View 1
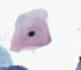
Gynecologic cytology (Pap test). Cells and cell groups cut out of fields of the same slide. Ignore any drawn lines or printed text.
{"finding": "superficial squamous cell(s)", "category": "normal cellular component"}
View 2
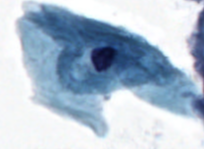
{"finding": "superficial squamous cell(s)", "category": "normal cellular component"}
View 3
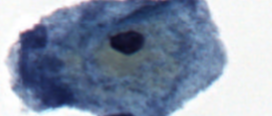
{"finding": "superficial squamous cell(s)", "category": "normal cellular component"}
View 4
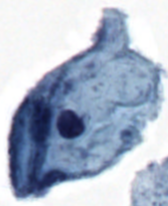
{"finding": "intermediate squamous cell(s)", "category": "normal cellular component"}
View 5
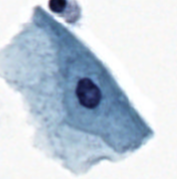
{"finding": "intermediate squamous cell(s)", "category": "normal cellular component"}
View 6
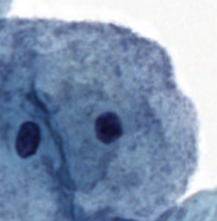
{"finding": "intermediate squamous cell(s)", "category": "normal cellular component"}